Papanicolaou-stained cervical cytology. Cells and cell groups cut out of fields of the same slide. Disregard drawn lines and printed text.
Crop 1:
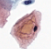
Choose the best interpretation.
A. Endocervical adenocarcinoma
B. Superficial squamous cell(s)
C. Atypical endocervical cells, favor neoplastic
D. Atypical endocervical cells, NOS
B. Superficial squamous cell(s)
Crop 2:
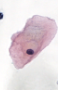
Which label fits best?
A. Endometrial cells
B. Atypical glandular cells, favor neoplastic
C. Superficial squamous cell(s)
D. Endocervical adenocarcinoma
C. Superficial squamous cell(s)
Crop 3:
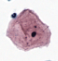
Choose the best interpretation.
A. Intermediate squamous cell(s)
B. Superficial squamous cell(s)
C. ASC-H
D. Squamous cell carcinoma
B. Superficial squamous cell(s)